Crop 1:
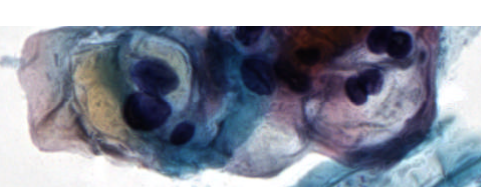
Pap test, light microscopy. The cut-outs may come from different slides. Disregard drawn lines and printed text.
Low-grade squamous intraepithelial lesion (LSIL).
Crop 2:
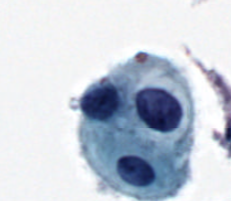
Read as ASC-H.
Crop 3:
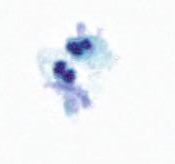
Interpretation: polymorphonuclear neutrophil(s).
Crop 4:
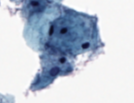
Gardnerella vaginalis. Category: organism.
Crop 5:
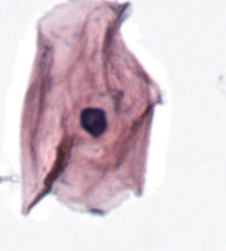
Superficial squamous cell(s).